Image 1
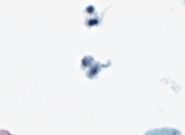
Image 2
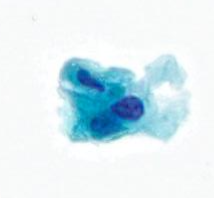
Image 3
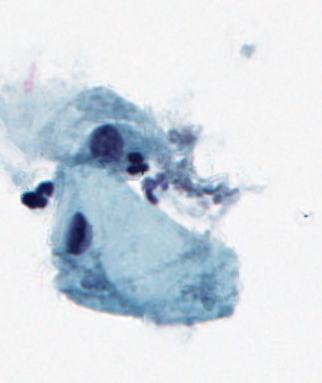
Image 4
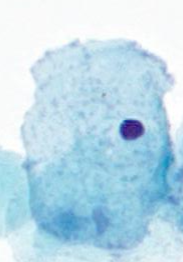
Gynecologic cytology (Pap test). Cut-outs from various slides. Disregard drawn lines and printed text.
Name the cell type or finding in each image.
Image 1: Trichomonas vaginalis
Image 2: atypical squamous cells of undetermined significance (ASC-US)
Image 3: parabasal cell(s)
Image 4: intermediate squamous cell(s)